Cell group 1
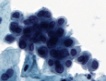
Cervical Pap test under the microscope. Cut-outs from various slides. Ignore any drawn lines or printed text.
Finding: high-grade squamous intraepithelial lesion (HSIL)
Category: epithelial cell abnormality, squamous
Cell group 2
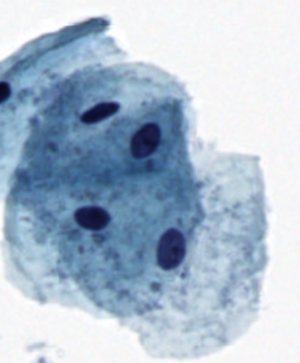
Finding: Gardnerella vaginalis (shift in flora suggestive of bacterial vaginosis)
Category: organism
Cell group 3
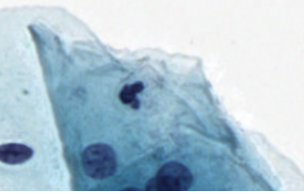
Finding: intermediate squamous cell(s)
Category: normal cellular component
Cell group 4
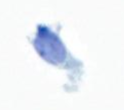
Finding: Trichomonas vaginalis
Category: organism
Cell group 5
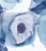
Finding: LSIL
Category: epithelial cell abnormality, squamous
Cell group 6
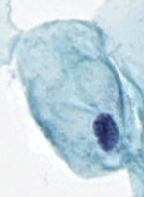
Finding: intermediate squamous cell(s)
Category: normal cellular component
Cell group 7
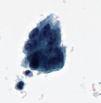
Finding: high-grade squamous intraepithelial lesion (HSIL)
Category: epithelial cell abnormality, squamous
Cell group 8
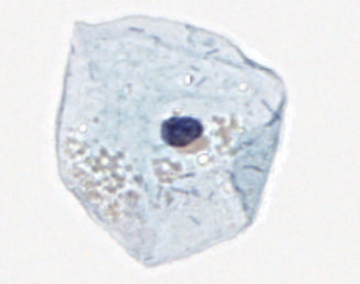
Finding: intermediate squamous cell(s)
Category: normal cellular component